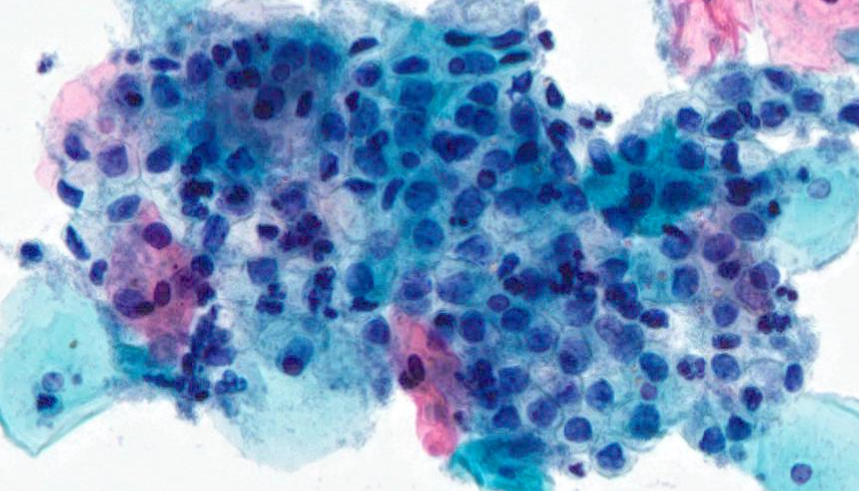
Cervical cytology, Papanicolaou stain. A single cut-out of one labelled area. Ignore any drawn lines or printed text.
Endocervical cell(s).